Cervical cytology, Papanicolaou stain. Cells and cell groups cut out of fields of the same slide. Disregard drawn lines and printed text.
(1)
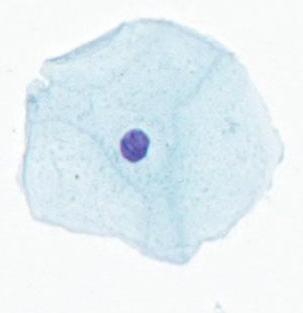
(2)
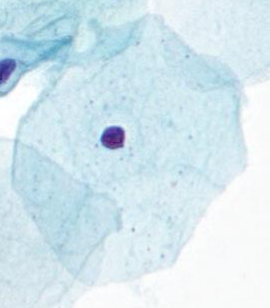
{"image_1": "intermediate squamous cell(s)", "image_2": "superficial squamous cell(s)"}